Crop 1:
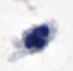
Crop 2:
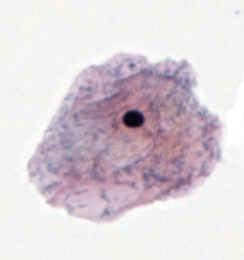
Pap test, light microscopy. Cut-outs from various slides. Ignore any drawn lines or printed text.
Crop 1: polymorphonuclear neutrophil(s)
Crop 2: superficial squamous cell(s)